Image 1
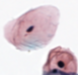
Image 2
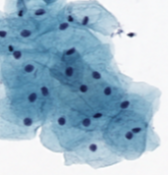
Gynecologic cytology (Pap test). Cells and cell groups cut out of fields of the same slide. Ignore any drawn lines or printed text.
Image 1: superficial squamous cell(s)
Image 2: intermediate squamous cell(s)